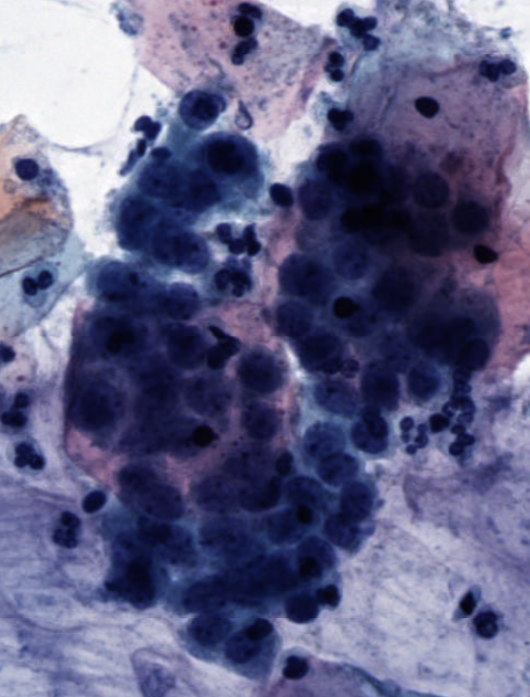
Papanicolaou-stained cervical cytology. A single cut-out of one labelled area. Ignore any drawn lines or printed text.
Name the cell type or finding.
Read as endocervical cell(s).